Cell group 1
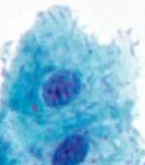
Cervical Pap test under the microscope.
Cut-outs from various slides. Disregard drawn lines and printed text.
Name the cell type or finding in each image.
Interpretation: Gardnerella vaginalis.
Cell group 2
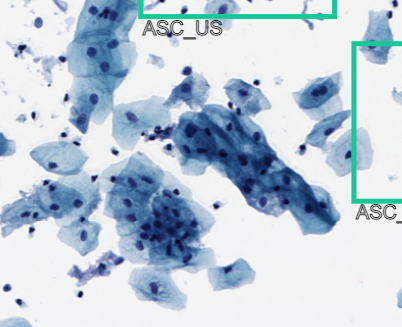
Intermediate squamous cell(s). Category: normal cellular component.
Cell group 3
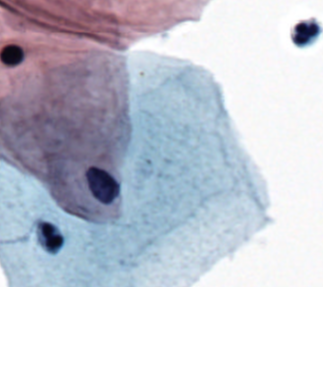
This shows intermediate squamous cell(s).
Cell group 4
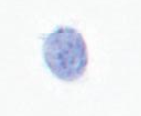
Interpretation: lymphocyte(s).
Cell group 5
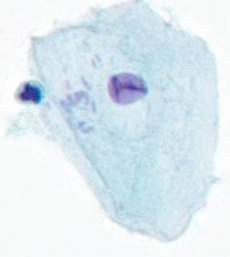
Intermediate squamous cell(s).
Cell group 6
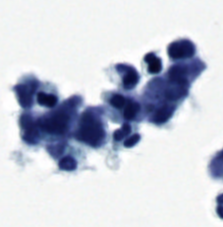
Interpretation: neutrophil(s).